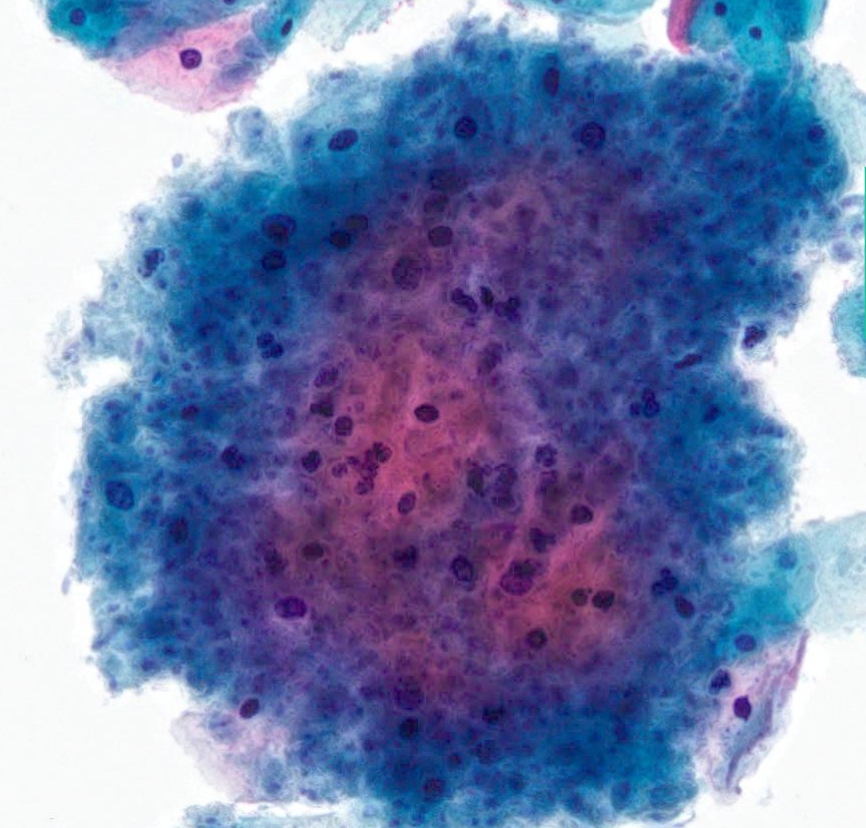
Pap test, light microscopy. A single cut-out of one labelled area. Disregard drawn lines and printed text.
Read as Trichomonas vaginalis.